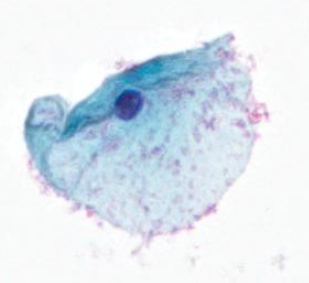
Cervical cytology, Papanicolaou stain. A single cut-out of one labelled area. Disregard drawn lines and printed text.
{"finding": "intermediate squamous cell(s)", "category": "normal cellular component"}